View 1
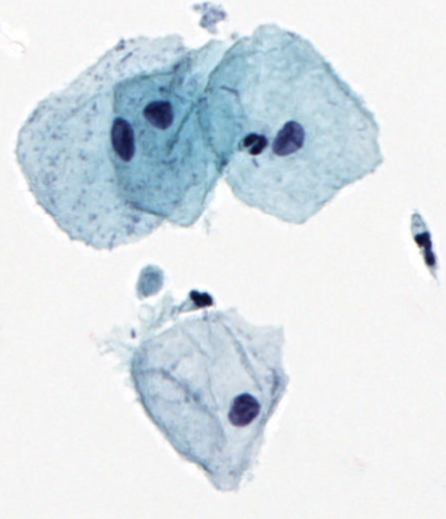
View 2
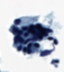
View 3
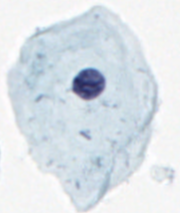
Gynecologic cytology (Pap test).
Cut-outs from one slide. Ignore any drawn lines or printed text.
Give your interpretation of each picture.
View 1: intermediate squamous cell(s)
View 2: endocervical cell(s)
View 3: intermediate squamous cell(s)